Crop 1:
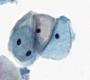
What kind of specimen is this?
Cervical cytology, Papanicolaou stain.
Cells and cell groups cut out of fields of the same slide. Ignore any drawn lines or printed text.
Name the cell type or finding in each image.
Superficial squamous cell(s). Category: normal cellular component.
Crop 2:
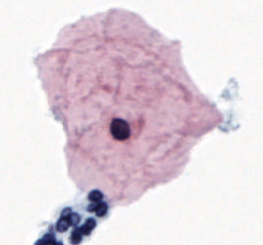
Superficial squamous cell(s).
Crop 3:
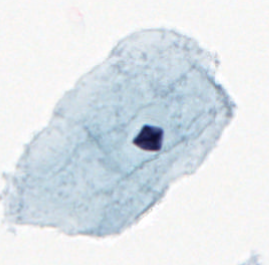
This shows superficial squamous cell(s).
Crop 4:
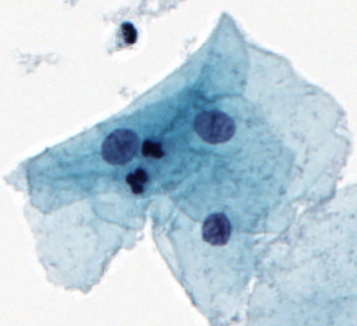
Read as intermediate squamous cell(s).
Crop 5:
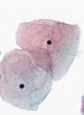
Read as superficial squamous cell(s).